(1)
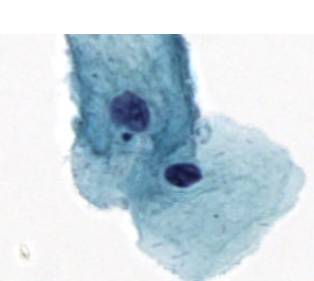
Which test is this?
Cervical cytology, Papanicolaou stain.
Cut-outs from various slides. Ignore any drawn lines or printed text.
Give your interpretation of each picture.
Interpretation: intermediate squamous cell(s).
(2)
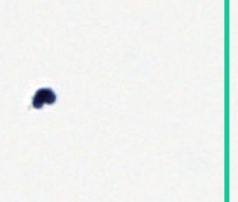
The finding here is neutrophil(s).
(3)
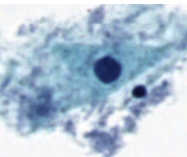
The finding here is superficial squamous cell(s).
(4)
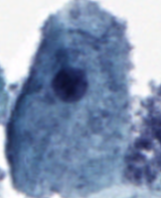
Read as shift in flora suggestive of bacterial vaginosis.
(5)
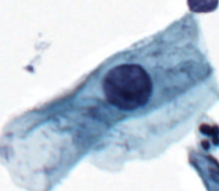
This shows intermediate squamous cell(s).
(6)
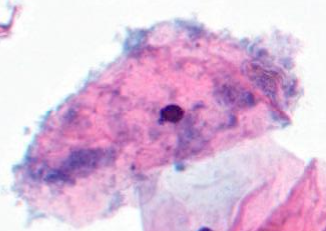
Seen here: shift in flora suggestive of bacterial vaginosis (category: organism).
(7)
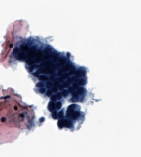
Seen here: endocervical cell(s) (category: normal cellular component).
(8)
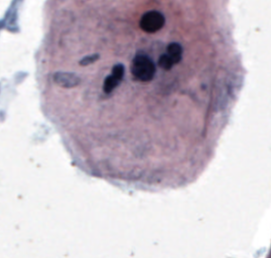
Seen here: superficial squamous cell(s) (category: normal cellular component).